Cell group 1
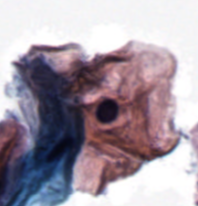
Cervical cytology, Papanicolaou stain.
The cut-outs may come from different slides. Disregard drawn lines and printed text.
Finding: superficial squamous cell(s)
Category: normal cellular component
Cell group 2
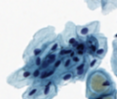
Finding: atypical squamous cells of undetermined significance (ASC-US)
Category: epithelial cell abnormality, squamous
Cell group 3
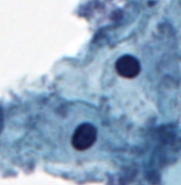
Finding: superficial squamous cell(s)
Category: normal cellular component
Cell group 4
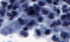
Finding: neutrophil(s)
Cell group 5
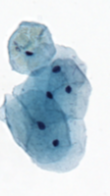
Finding: intermediate squamous cell(s)
Category: normal cellular component
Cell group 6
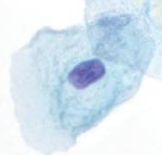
Finding: intermediate squamous cell(s)
Category: normal cellular component